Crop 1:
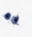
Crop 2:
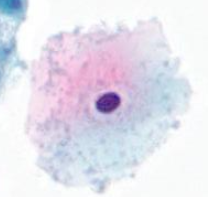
Pap test, light microscopy.
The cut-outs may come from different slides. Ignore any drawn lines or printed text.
Crop 1: polymorphonuclear neutrophil(s)
Crop 2: superficial squamous cell(s)